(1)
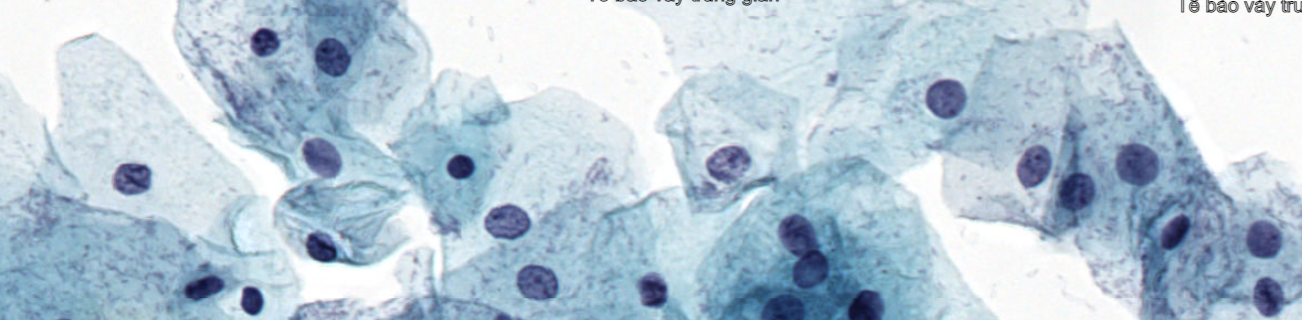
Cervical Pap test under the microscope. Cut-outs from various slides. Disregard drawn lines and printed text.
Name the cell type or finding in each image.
Read as intermediate squamous cell(s).
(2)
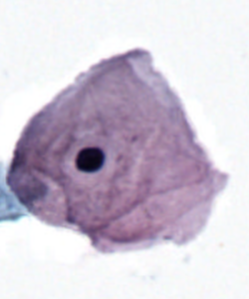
Superficial squamous cell(s).
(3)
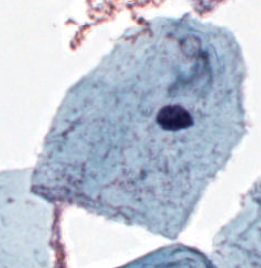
Intermediate squamous cell(s). Category: normal cellular component.
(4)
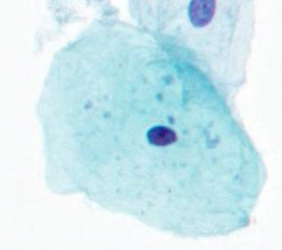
Read as superficial squamous cell(s).